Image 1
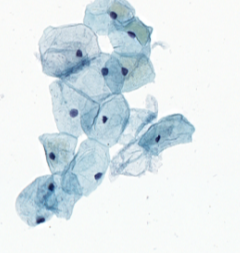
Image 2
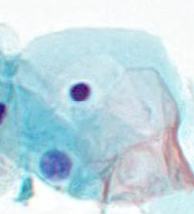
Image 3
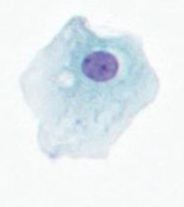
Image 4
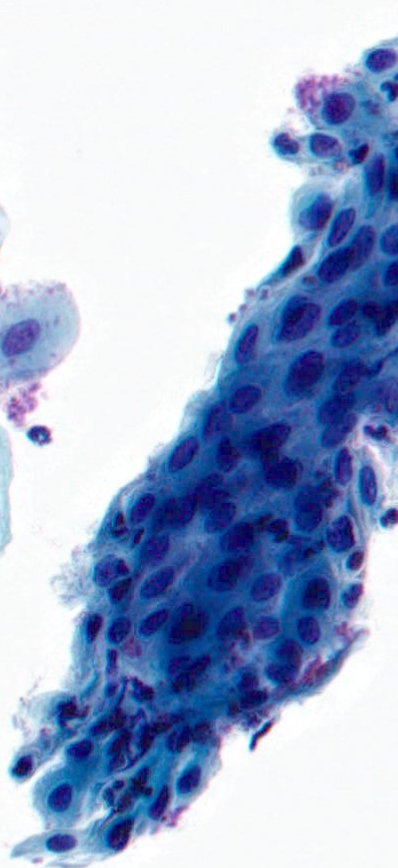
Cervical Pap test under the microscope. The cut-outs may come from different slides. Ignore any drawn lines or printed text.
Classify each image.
Image 1: superficial squamous cell(s)
Image 2: intermediate squamous cell(s)
Image 3: intermediate squamous cell(s)
Image 4: parabasal cell(s)